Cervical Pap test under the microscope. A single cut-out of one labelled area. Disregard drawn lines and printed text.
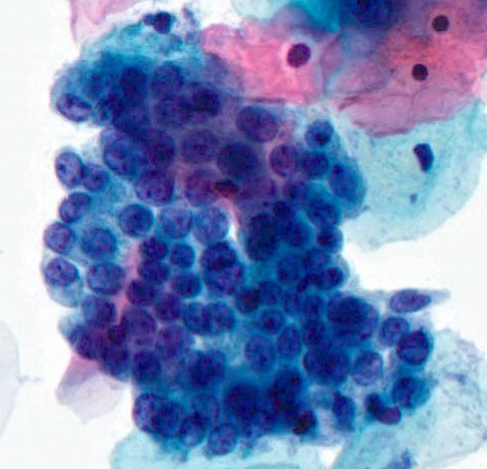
{"finding": "endocervical cell(s)", "category": "normal cellular component"}